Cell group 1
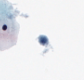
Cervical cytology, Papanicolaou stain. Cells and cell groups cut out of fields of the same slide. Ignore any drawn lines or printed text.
Finding: Trichomonas vaginalis
Category: organism
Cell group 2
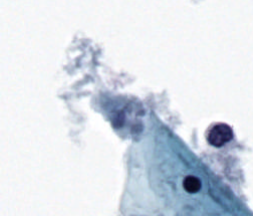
Finding: Trichomonas vaginalis
Category: organism
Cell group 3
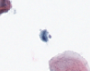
Finding: Trichomonas vaginalis
Category: organism
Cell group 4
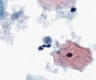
Finding: Trichomonas vaginalis
Category: organism
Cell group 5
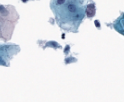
Finding: Trichomonas vaginalis
Category: organism
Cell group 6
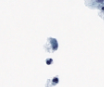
Finding: Trichomonas vaginalis
Category: organism
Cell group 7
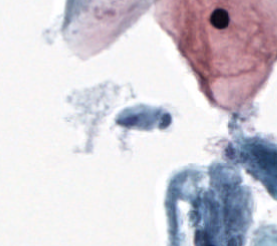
Finding: Trichomonas vaginalis
Category: organism
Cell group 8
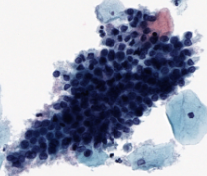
Finding: endocervical cell(s)
Category: normal cellular component